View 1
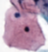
Gynecologic cytology (Pap test).
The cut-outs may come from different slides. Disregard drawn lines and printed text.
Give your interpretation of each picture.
This shows superficial squamous cell(s).
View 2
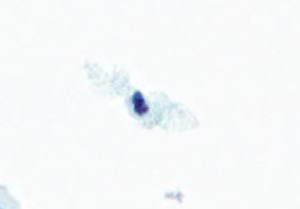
Interpretation: neutrophil(s).
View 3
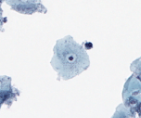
This shows squamous cell(s) with a perinuclear halo.
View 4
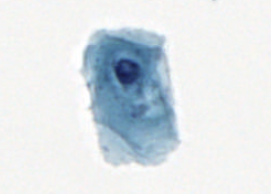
Read as squamous metaplasia.
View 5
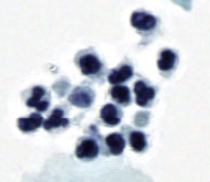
Interpretation: neutrophil(s).
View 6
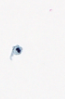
Neutrophil(s).
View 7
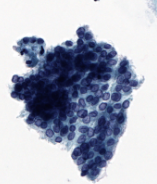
High-grade squamous intraepithelial lesion (HSIL). Category: epithelial cell abnormality, squamous.
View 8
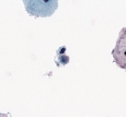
This shows Trichomonas vaginalis.